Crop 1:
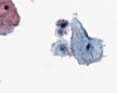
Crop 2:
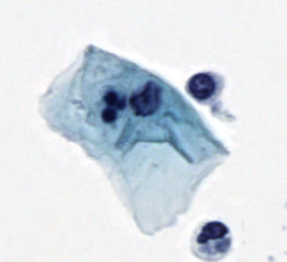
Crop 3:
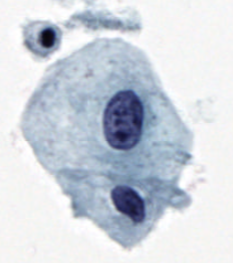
Gynecologic cytology (Pap test).
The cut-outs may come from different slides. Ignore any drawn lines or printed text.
Crop 1: Trichomonas vaginalis
Crop 2: intermediate squamous cell(s)
Crop 3: intermediate squamous cell(s)